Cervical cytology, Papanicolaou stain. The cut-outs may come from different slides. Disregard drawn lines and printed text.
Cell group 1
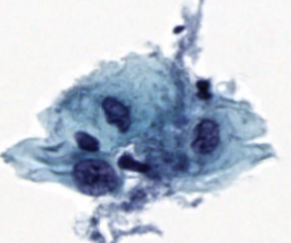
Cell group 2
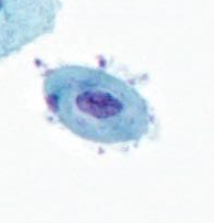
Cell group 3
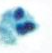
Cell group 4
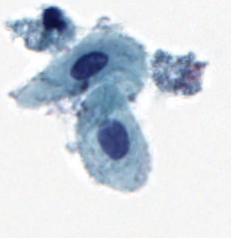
Cell group 1: ASC-US
Cell group 2: atypical squamous cells, cannot exclude HSIL (ASC-H)
Cell group 3: neutrophil(s)
Cell group 4: parabasal cell(s)